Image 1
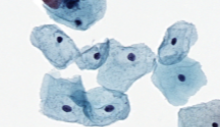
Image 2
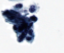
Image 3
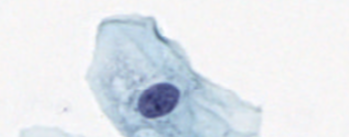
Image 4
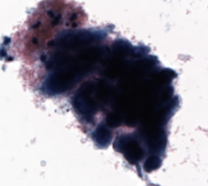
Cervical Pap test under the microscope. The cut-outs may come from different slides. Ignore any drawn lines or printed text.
Image 1: intermediate squamous cell(s)
Image 2: neutrophil(s)
Image 3: intermediate squamous cell(s)
Image 4: HSV-infected cell(s)